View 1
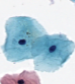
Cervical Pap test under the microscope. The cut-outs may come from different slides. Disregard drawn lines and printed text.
Finding: intermediate squamous cell(s)
Category: normal cellular component
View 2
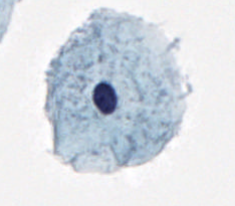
Finding: superficial squamous cell(s)
Category: normal cellular component
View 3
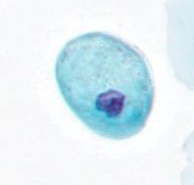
Finding: squamous metaplasia
Category: non-neoplastic finding
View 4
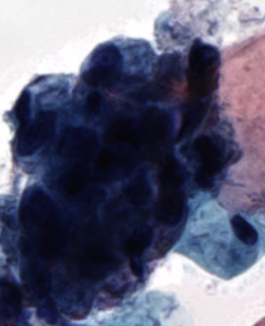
Finding: endocervical glandular cell(s)
Category: normal cellular component
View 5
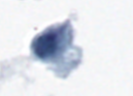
Finding: Trichomonas vaginalis
Category: organism